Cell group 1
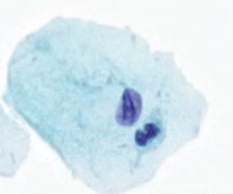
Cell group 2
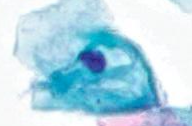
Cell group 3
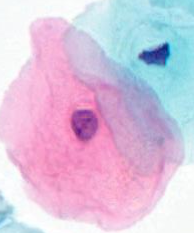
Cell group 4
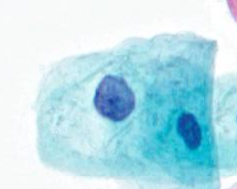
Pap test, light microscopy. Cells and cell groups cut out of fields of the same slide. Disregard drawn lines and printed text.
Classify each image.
Cell group 1: intermediate squamous cell(s)
Cell group 2: intermediate squamous cell(s)
Cell group 3: superficial squamous cell(s)
Cell group 4: atypical squamous cells of undetermined significance (ASC-US)